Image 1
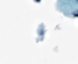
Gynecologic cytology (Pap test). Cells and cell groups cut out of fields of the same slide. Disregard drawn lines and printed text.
This shows Trichomonas vaginalis.
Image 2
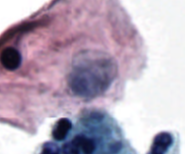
Trichomonas vaginalis. Category: organism.
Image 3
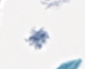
Read as Trichomonas vaginalis.
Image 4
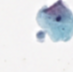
Interpretation: Trichomonas vaginalis.